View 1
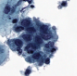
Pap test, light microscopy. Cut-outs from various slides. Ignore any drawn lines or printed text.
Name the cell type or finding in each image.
Atypical squamous cells, cannot exclude HSIL (ASC-H).
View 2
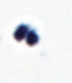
Read as neutrophil(s).
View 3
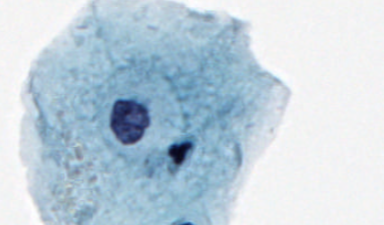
The finding here is intermediate squamous cell(s).